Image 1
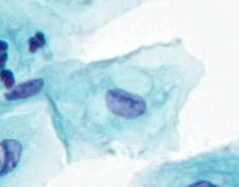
Cervical cytology, Papanicolaou stain.
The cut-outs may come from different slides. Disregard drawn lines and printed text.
This shows intermediate squamous cell(s).
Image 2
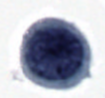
The finding here is high-grade squamous intraepithelial lesion (HSIL).
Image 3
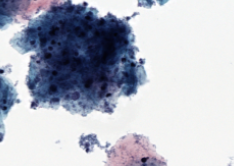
Seen here: Gardnerella vaginalis (category: organism).